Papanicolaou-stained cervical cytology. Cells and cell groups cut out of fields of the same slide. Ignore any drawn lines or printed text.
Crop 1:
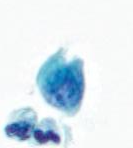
The finding here is polymorphonuclear neutrophil(s).
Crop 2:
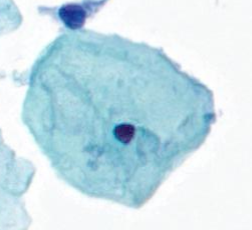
Superficial squamous cell(s).
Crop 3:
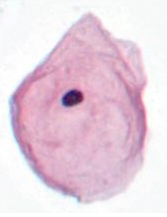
Seen here: superficial squamous cell(s) (category: normal cellular component).
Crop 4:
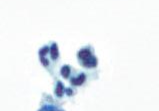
The finding here is polymorphonuclear neutrophil(s).